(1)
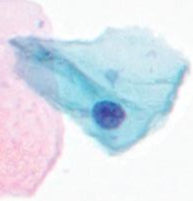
Cervical Pap test under the microscope.
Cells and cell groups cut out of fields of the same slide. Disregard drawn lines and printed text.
Read as intermediate squamous cell(s).
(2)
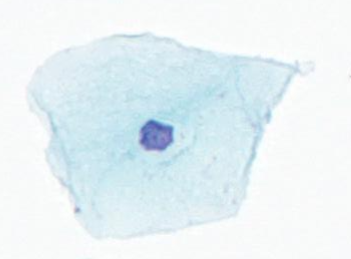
Interpretation: intermediate squamous cell(s).
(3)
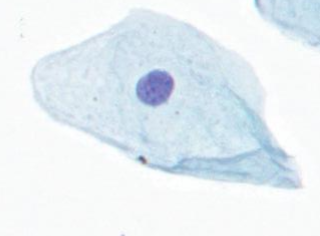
Read as intermediate squamous cell(s).
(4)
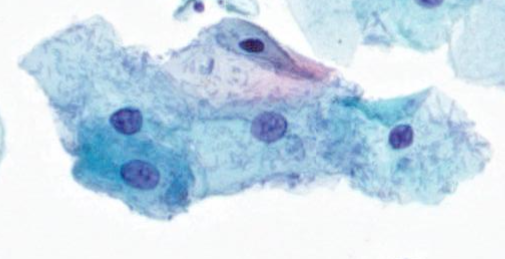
Read as intermediate squamous cell(s).
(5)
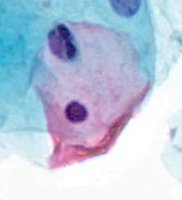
Seen here: superficial squamous cell(s) (category: normal cellular component).
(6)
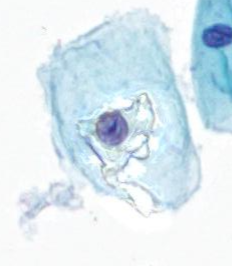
Seen here: intermediate squamous cell(s) (category: normal cellular component).
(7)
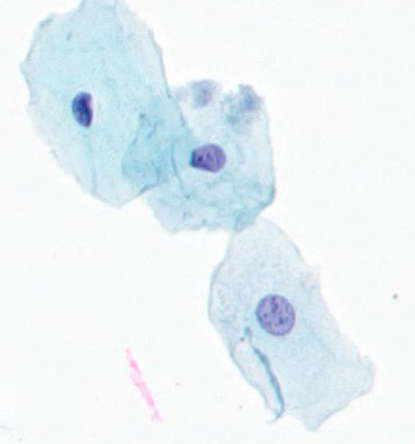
Intermediate squamous cell(s). Category: normal cellular component.
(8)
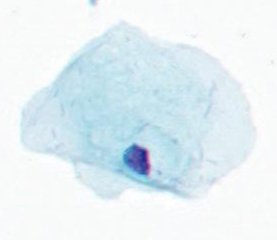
The finding here is intermediate squamous cell(s).